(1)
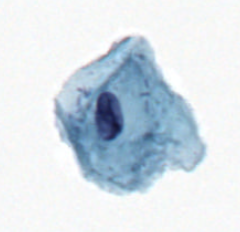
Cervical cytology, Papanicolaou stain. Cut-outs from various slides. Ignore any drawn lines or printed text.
{"finding": "intermediate squamous cell(s)", "category": "normal cellular component"}
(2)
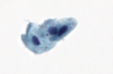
{"finding": "parabasal cell(s)", "category": "normal cellular component"}
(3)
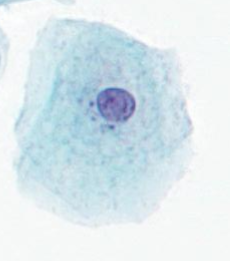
{"finding": "intermediate squamous cell(s)", "category": "normal cellular component"}